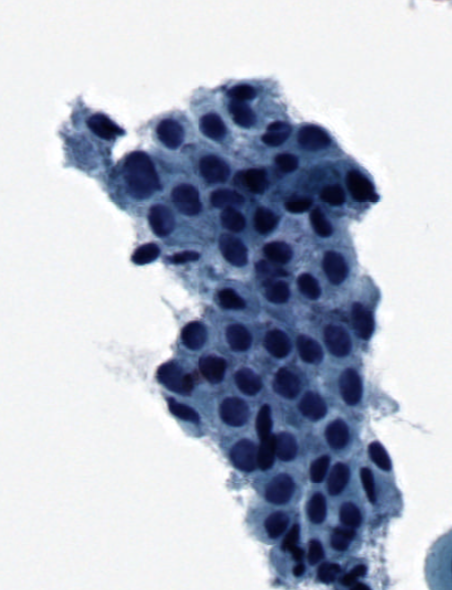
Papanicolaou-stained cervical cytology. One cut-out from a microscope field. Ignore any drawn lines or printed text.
Endocervical cell(s).